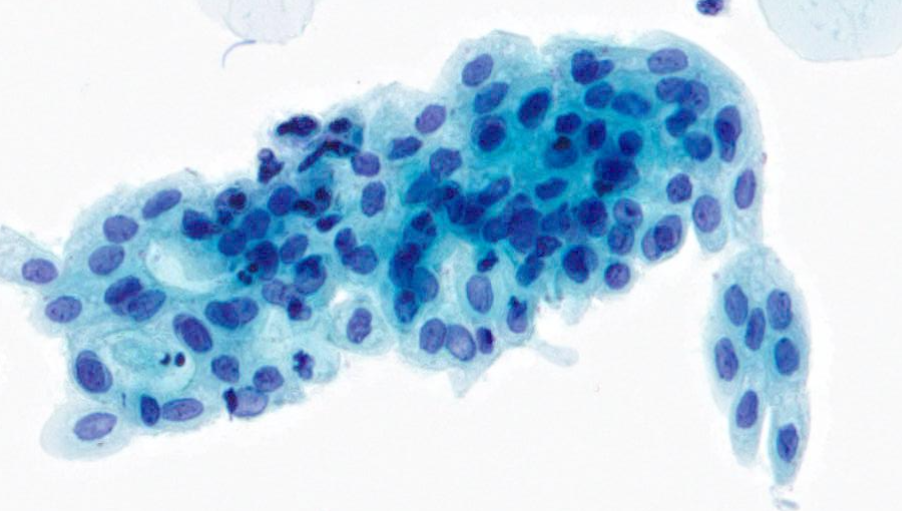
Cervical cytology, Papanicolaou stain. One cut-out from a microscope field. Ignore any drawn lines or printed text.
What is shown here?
Seen here: squamous metaplasia (category: non-neoplastic finding).